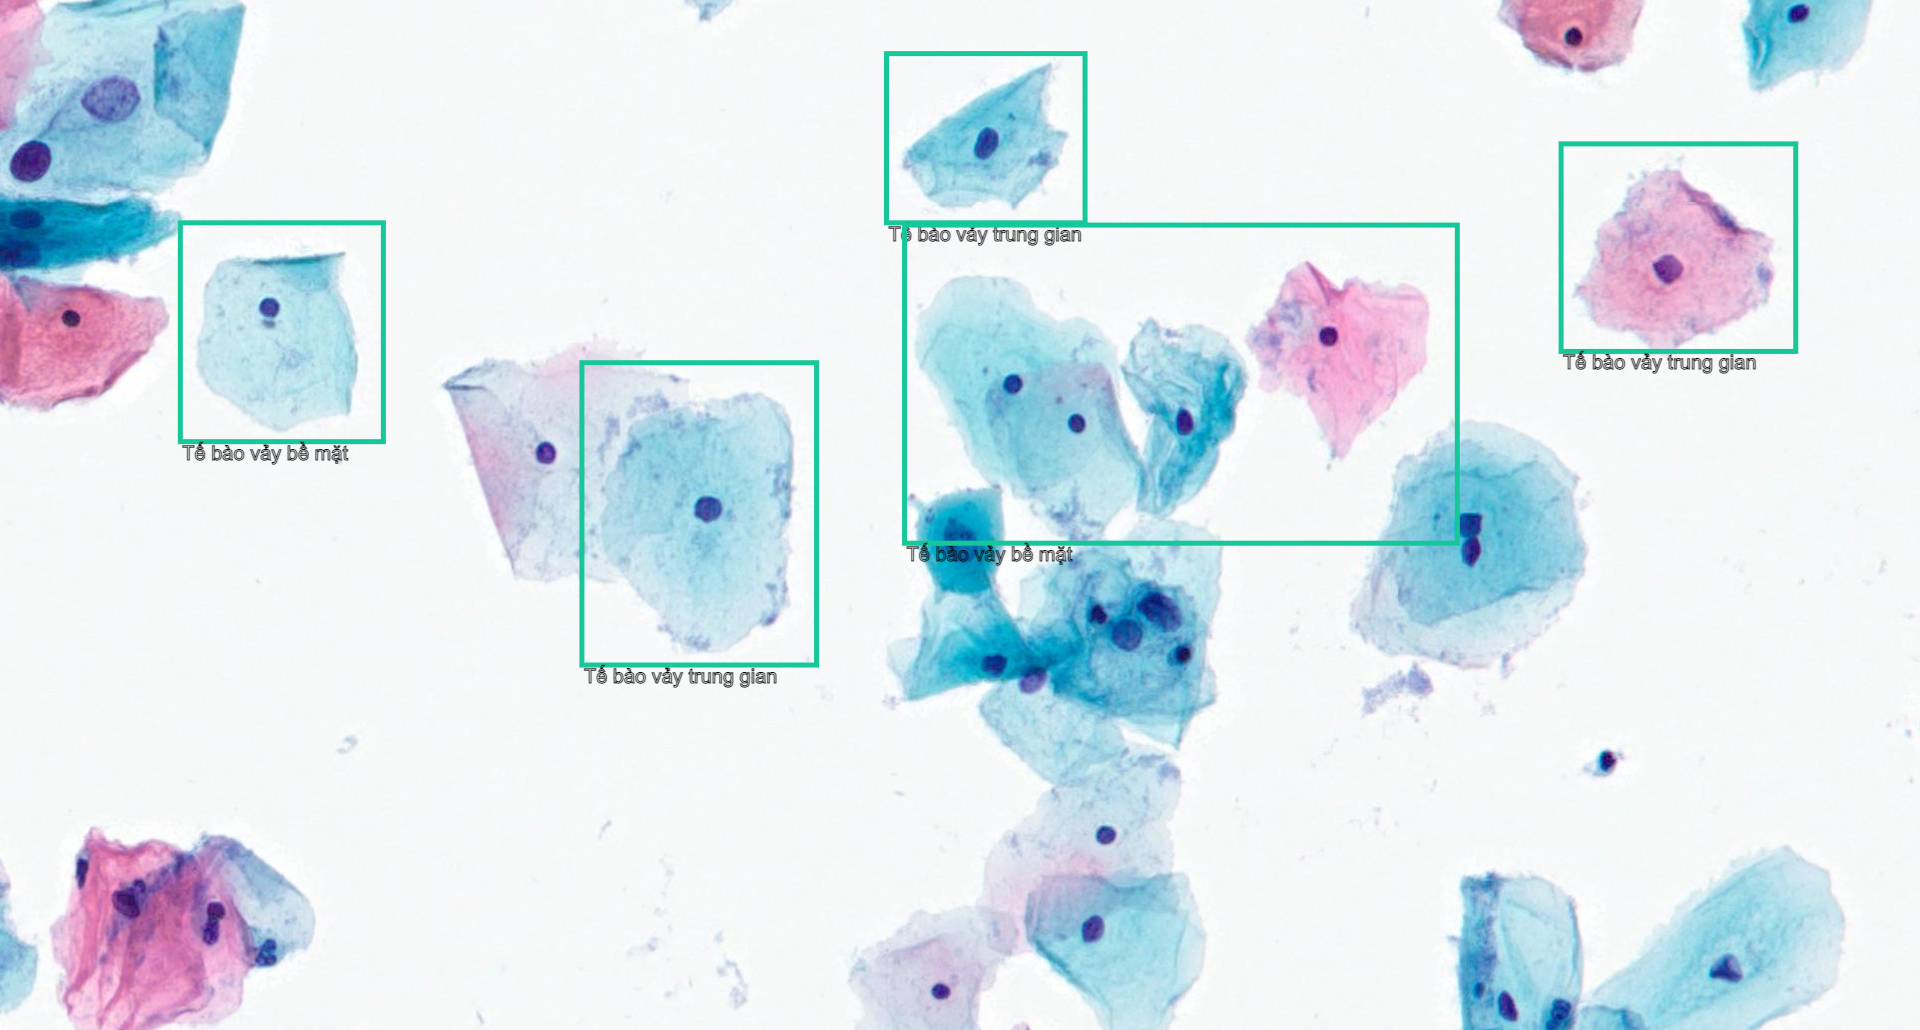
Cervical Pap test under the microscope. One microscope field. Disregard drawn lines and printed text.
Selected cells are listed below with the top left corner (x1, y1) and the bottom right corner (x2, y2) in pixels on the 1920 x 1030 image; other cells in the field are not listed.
1. Superficial squamous cell(s): x1=180, y1=223, x2=383, y2=442
2. Intermediate squamous cell(s): x1=886, y1=54, x2=1085, y2=223
3. Superficial squamous cell(s): x1=905, y1=225, x2=1457, y2=543
4. Intermediate squamous cell(s): x1=1561, y1=144, x2=1796, y2=351